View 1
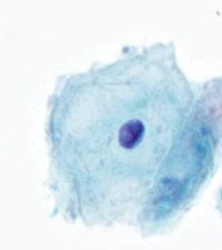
Cervical cytology, Papanicolaou stain.
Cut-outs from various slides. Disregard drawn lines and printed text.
Finding: intermediate squamous cell(s)
Category: normal cellular component
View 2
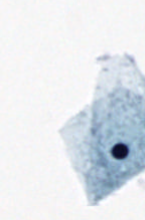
Finding: intermediate squamous cell(s)
Category: normal cellular component
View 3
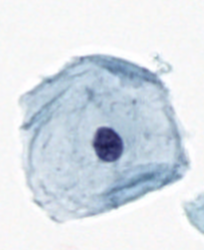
Finding: intermediate squamous cell(s)
Category: normal cellular component
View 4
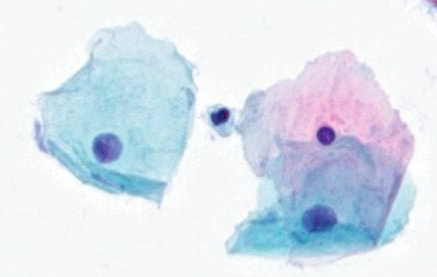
Finding: intermediate squamous cell(s)
Category: normal cellular component
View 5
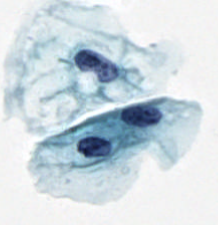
Finding: intermediate squamous cell(s)
Category: normal cellular component